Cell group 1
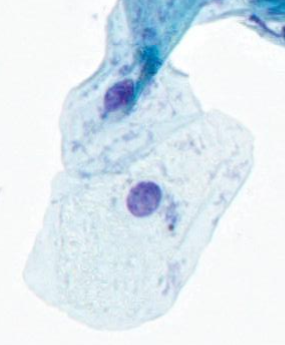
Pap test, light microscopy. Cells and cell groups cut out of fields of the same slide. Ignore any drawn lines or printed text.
Finding: intermediate squamous cell(s)
Category: normal cellular component
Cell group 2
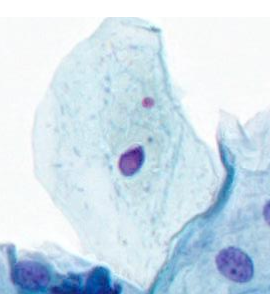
Finding: ASC-US
Category: epithelial cell abnormality, squamous
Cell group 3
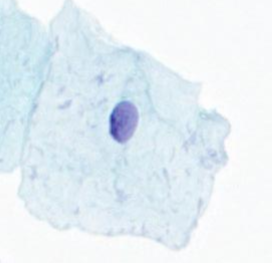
Finding: ASC-US
Category: epithelial cell abnormality, squamous